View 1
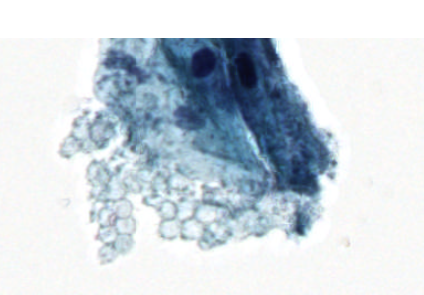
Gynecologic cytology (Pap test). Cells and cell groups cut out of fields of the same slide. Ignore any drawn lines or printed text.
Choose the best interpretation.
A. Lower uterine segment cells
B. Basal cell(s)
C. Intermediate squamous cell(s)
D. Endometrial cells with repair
C. Intermediate squamous cell(s)
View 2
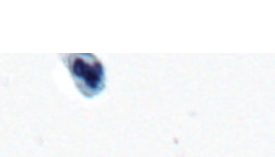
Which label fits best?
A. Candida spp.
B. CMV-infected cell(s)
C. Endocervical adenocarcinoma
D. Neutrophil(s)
D. Neutrophil(s)